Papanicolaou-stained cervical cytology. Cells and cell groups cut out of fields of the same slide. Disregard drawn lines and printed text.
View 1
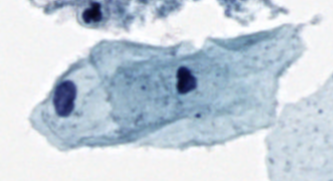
This shows superficial squamous cell(s).
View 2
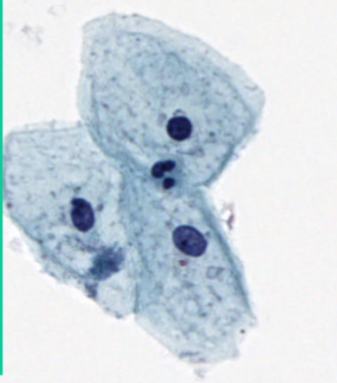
Superficial squamous cell(s).
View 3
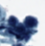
Seen here: basal cell(s) (category: normal cellular component).
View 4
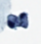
Interpretation: endocervical glandular cell(s).